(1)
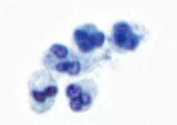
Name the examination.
Papanicolaou-stained cervical cytology.
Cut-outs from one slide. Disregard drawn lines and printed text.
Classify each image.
Interpretation: polymorphonuclear neutrophil(s).
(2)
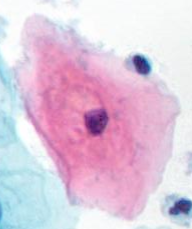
Superficial squamous cell(s). Category: normal cellular component.
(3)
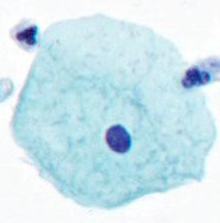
Seen here: intermediate squamous cell(s) (category: normal cellular component).
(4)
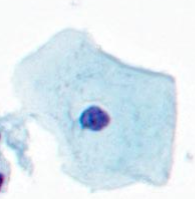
This shows intermediate squamous cell(s).
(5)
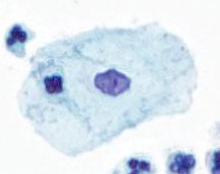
Read as intermediate squamous cell(s).
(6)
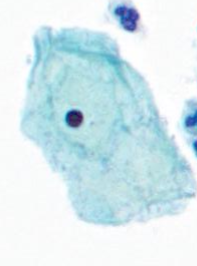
Read as superficial squamous cell(s).